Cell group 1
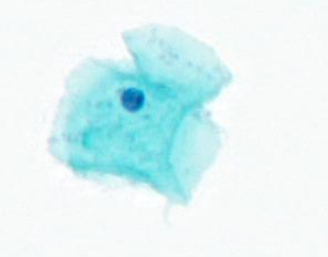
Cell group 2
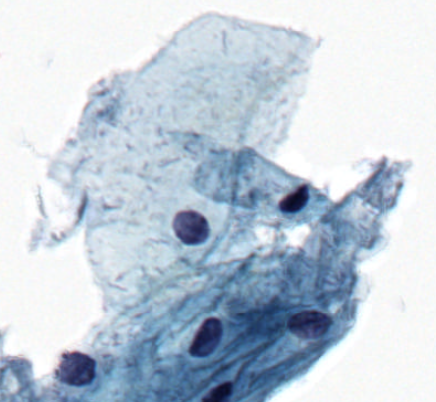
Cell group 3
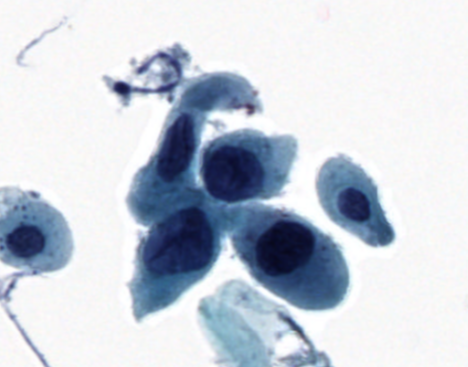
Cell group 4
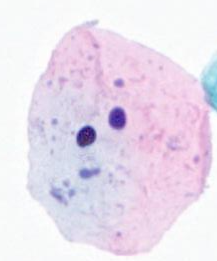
Gynecologic cytology (Pap test).
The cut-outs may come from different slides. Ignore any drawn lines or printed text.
Cell group 1: superficial squamous cell(s)
Cell group 2: intermediate squamous cell(s)
Cell group 3: HSIL
Cell group 4: superficial squamous cell(s)